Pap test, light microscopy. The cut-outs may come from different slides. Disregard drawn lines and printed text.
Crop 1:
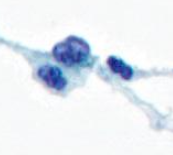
Interpretation: neutrophil(s).
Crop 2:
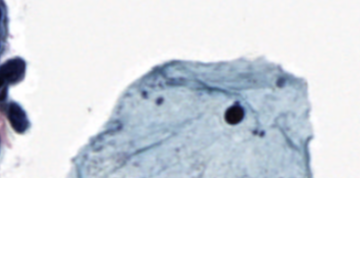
Seen here: superficial squamous cell(s) (category: normal cellular component).
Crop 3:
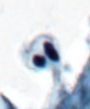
Neutrophil(s).